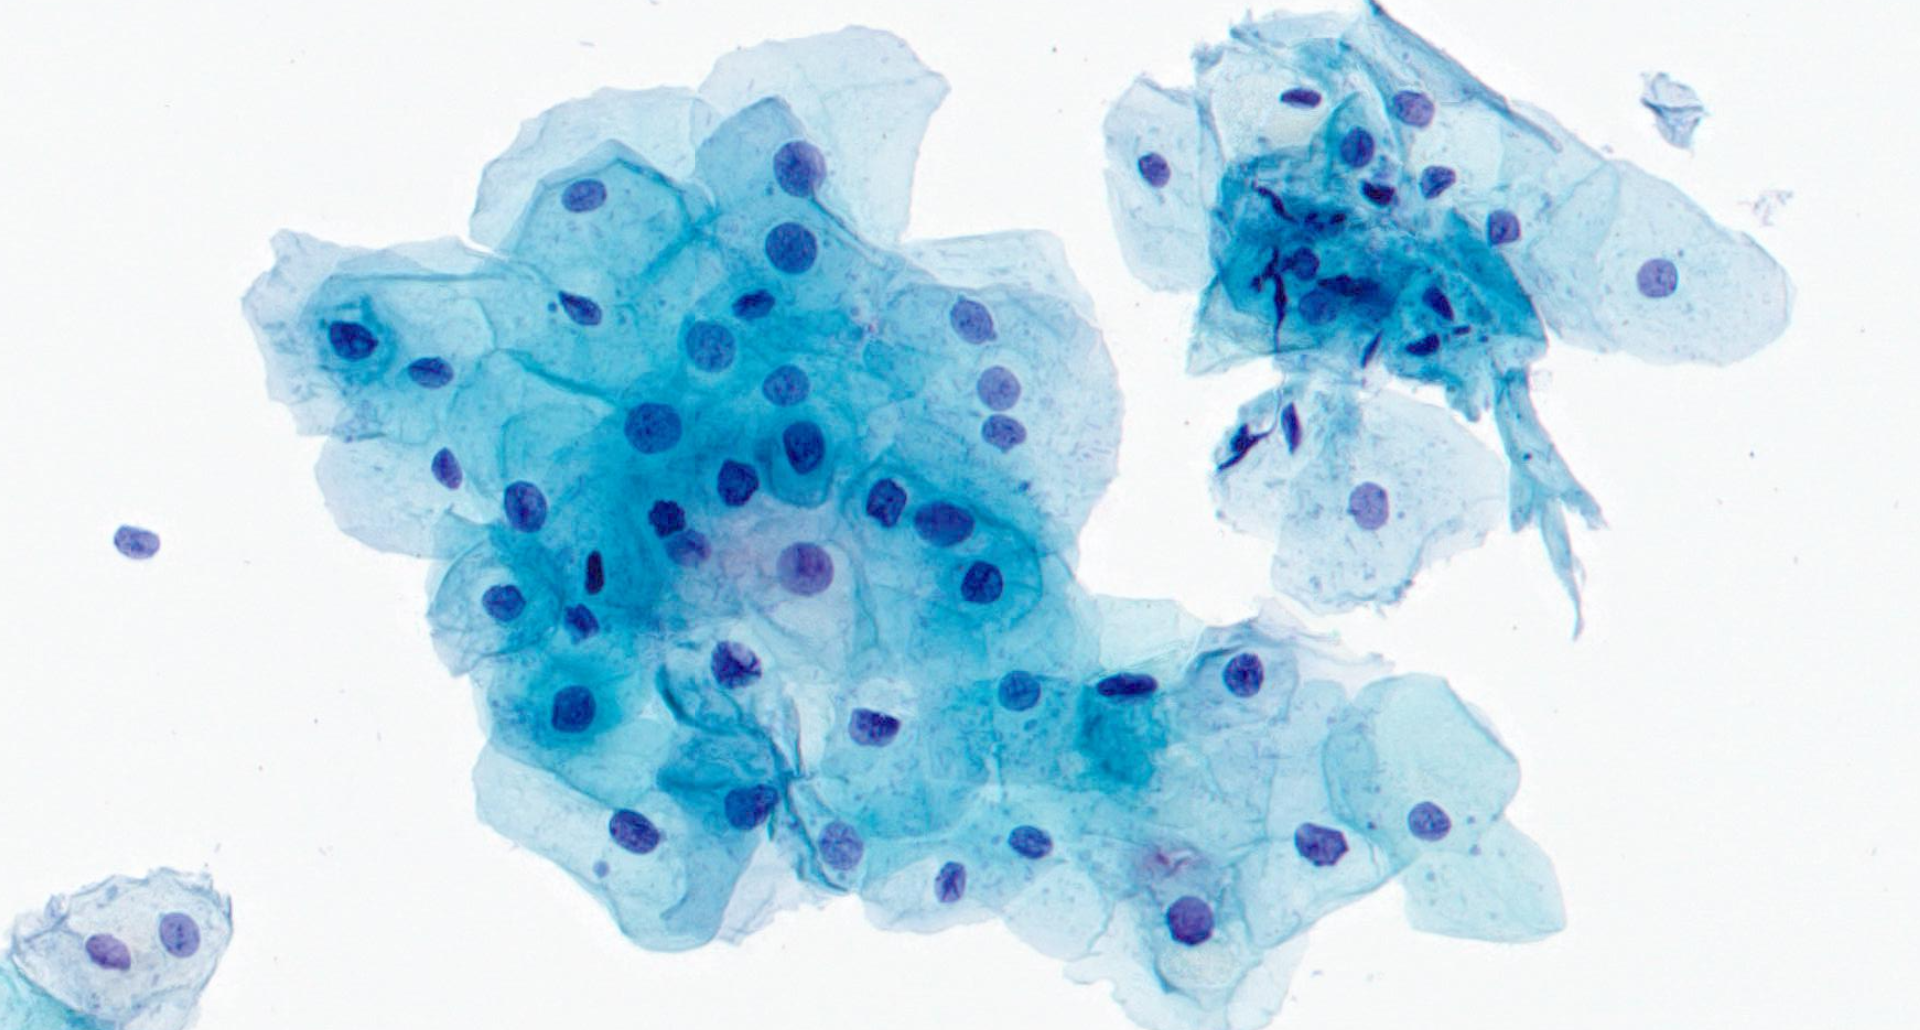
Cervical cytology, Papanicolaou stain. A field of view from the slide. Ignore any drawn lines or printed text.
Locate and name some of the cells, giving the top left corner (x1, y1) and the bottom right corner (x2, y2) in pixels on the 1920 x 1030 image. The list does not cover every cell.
1. Intermediate squamous cell(s): x1=1094, y1=6, x2=1803, y2=640